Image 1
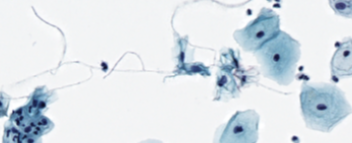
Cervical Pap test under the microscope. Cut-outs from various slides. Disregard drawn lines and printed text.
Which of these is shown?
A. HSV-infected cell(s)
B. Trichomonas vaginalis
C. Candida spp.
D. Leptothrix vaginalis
C. Candida spp.
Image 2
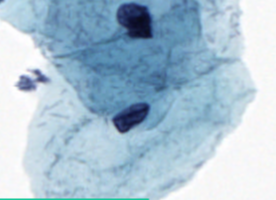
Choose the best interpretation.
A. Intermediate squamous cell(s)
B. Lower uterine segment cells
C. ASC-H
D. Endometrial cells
A. Intermediate squamous cell(s)
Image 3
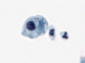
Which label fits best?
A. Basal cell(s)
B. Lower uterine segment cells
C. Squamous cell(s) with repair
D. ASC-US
D. ASC-US